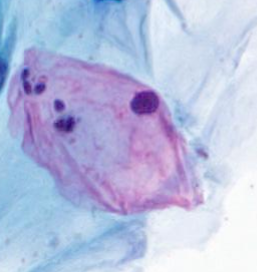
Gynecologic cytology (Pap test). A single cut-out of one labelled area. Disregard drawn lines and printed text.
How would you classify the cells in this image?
Read as superficial squamous cell(s).